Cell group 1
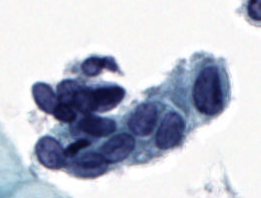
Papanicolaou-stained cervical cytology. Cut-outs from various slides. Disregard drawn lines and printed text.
Interpretation: HSIL.
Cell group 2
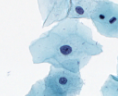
The finding here is intermediate squamous cell(s).
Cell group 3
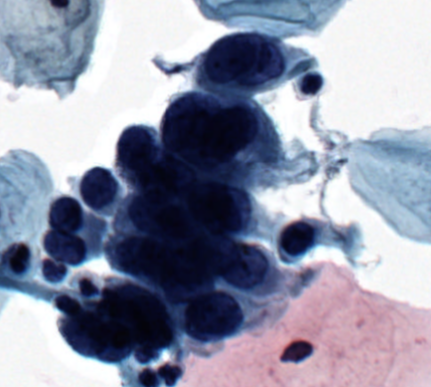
Seen here: adenocarcinoma in situ (AIS) (category: epithelial cell abnormality, glandular).
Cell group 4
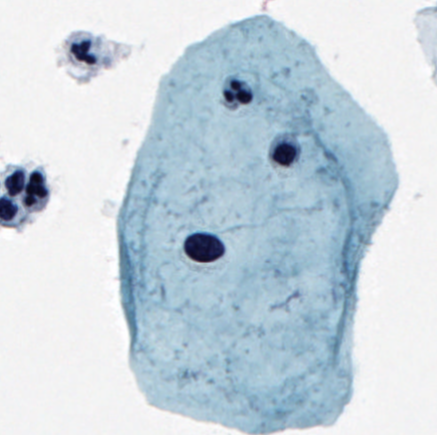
Intermediate squamous cell(s). Category: normal cellular component.
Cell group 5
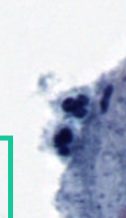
This shows polymorphonuclear neutrophil(s).
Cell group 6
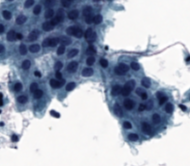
Parabasal cell(s).
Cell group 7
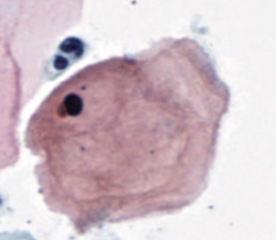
Read as superficial squamous cell(s).
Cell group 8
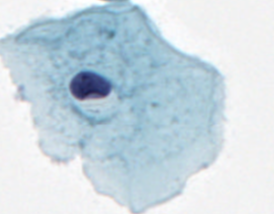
This shows intermediate squamous cell(s).